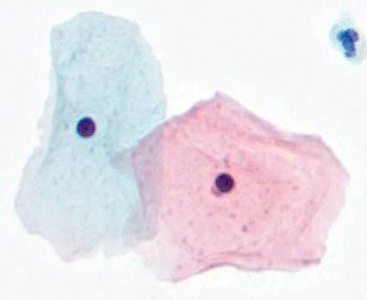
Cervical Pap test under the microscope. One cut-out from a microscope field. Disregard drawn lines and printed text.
Seen here: superficial squamous cell(s) (category: normal cellular component).